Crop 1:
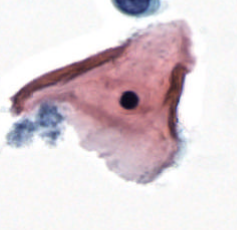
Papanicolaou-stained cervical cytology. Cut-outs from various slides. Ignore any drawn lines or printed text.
Finding: superficial squamous cell(s)
Category: normal cellular component
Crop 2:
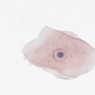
Finding: superficial squamous cell(s)
Category: normal cellular component
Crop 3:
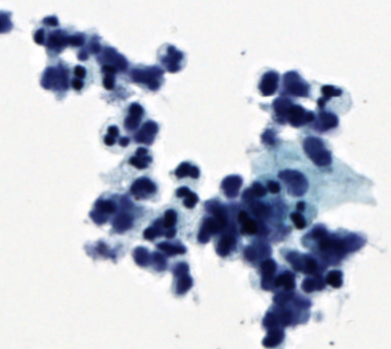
Finding: polymorphonuclear neutrophil(s)
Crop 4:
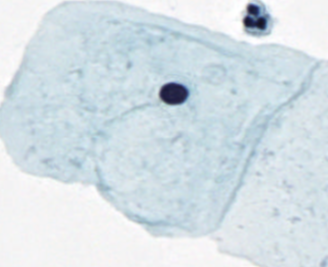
Finding: superficial squamous cell(s)
Category: normal cellular component
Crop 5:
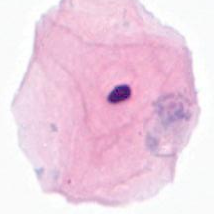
Finding: superficial squamous cell(s)
Category: normal cellular component
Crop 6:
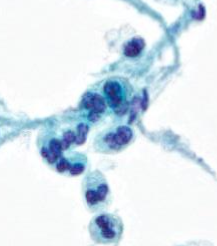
Finding: polymorphonuclear neutrophil(s)